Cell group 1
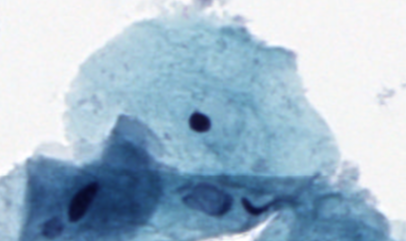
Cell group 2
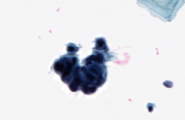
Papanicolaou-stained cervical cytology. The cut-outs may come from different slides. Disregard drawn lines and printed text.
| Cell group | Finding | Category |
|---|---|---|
| 1 | superficial squamous cell(s) | normal cellular component |
| 2 | HSIL | epithelial cell abnormality, squamous |